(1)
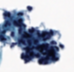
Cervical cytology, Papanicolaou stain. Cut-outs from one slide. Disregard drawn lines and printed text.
{"finding": "neutrophil(s)"}
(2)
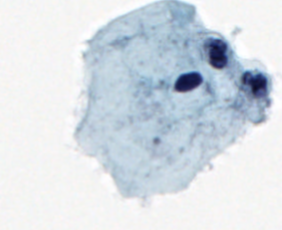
{"finding": "intermediate squamous cell(s)", "category": "normal cellular component"}
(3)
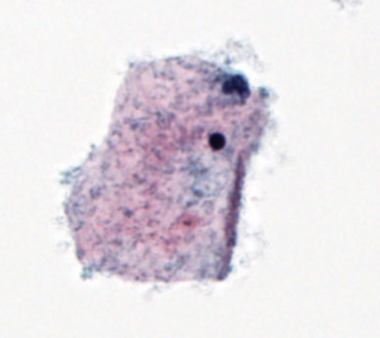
{"finding": "superficial squamous cell(s)", "category": "normal cellular component"}